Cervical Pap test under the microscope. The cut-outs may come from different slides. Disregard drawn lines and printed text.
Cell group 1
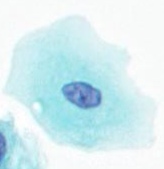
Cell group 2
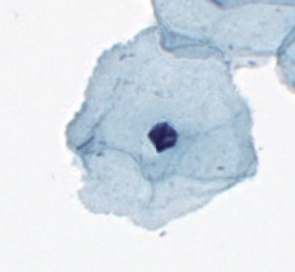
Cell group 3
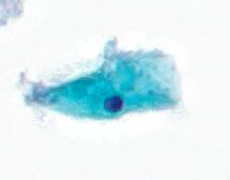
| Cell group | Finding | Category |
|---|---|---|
| 1 | intermediate squamous cell(s) | normal cellular component |
| 2 | superficial squamous cell(s) | normal cellular component |
| 3 | superficial squamous cell(s) | normal cellular component |